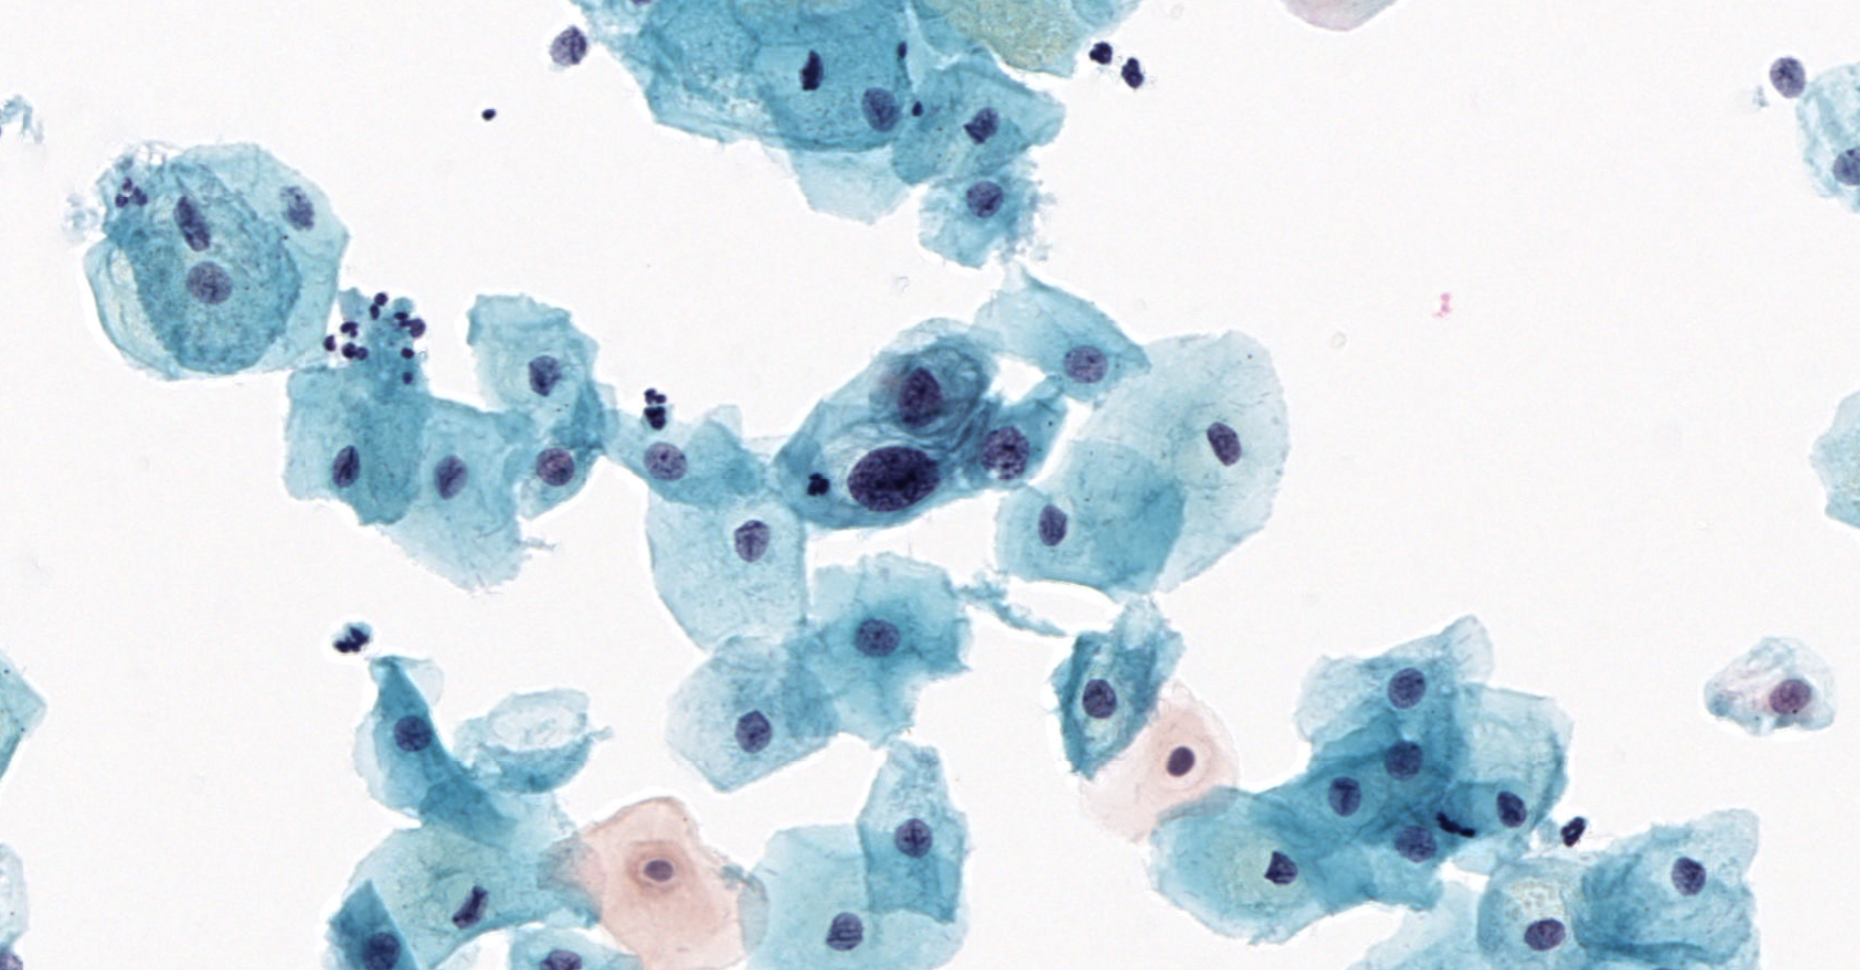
Gynecologic cytology (Pap test).
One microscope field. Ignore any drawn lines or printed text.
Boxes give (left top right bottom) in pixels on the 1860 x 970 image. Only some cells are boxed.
Low-grade squamous intraepithelial lesion (LSIL) at (703 293 1200 562)
Low-grade squamous intraepithelial lesion (LSIL) at (752 292 1101 536)